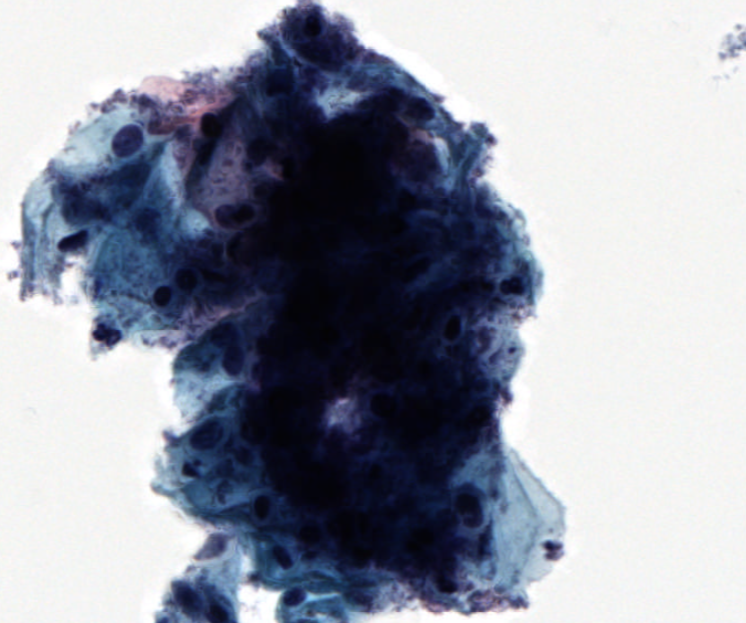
Cervical Pap test under the microscope.
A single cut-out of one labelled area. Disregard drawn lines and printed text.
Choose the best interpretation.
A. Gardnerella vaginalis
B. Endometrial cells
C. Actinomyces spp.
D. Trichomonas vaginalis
A. Gardnerella vaginalis